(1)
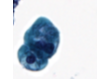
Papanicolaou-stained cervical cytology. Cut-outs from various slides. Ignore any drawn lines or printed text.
The finding here is squamous metaplasia.
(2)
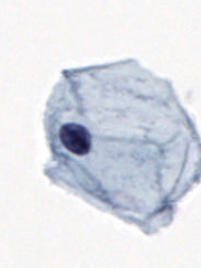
Intermediate squamous cell(s).
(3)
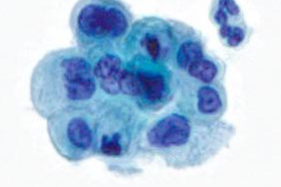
Seen here: HSIL (category: epithelial cell abnormality, squamous).
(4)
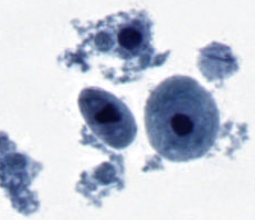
Seen here: parabasal cell(s) (category: normal cellular component).
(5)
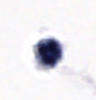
Interpretation: polymorphonuclear neutrophil(s).
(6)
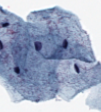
This shows intermediate squamous cell(s).